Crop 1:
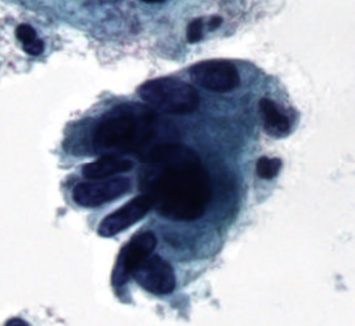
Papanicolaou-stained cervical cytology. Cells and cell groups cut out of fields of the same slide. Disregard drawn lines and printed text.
Adenocarcinoma in situ.
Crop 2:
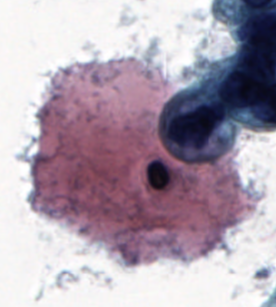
This shows superficial squamous cell(s).
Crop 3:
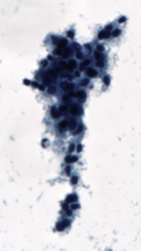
This shows atypical endocervical cells, not otherwise specified.
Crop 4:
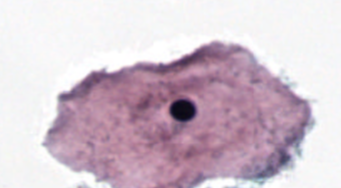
Seen here: superficial squamous cell(s) (category: normal cellular component).
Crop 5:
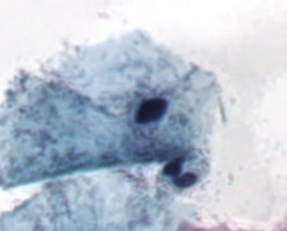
Interpretation: superficial squamous cell(s).